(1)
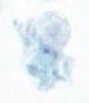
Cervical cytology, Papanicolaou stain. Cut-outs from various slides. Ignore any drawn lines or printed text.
{"finding": "Trichomonas vaginalis", "category": "organism"}
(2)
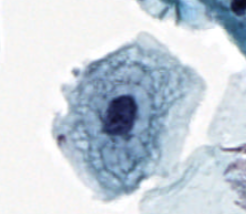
{"finding": "intermediate squamous cell(s)", "category": "normal cellular component"}
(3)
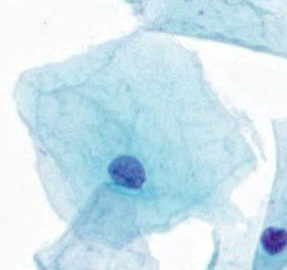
{"finding": "intermediate squamous cell(s)", "category": "normal cellular component"}
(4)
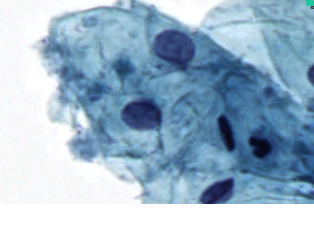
{"finding": "intermediate squamous cell(s)", "category": "normal cellular component"}
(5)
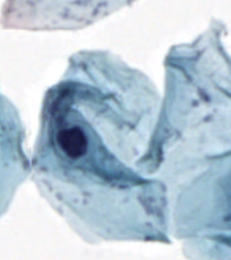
{"finding": "superficial squamous cell(s)", "category": "normal cellular component"}
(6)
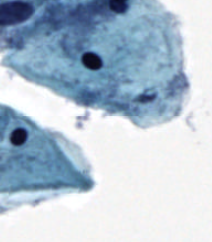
{"finding": "superficial squamous cell(s)", "category": "normal cellular component"}